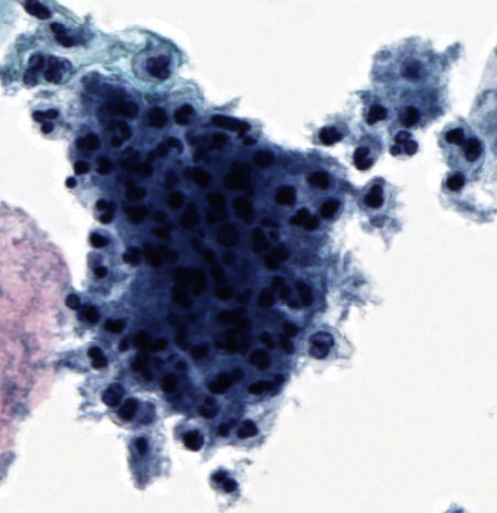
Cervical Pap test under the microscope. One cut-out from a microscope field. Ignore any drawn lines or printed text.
Interpretation: neutrophil(s).